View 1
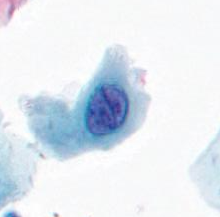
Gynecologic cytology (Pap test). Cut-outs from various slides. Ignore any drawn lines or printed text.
This shows cellular changes consistent with herpes simplex virus.
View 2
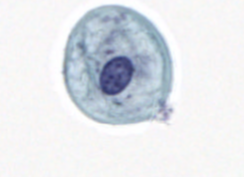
The finding here is parabasal cell(s).